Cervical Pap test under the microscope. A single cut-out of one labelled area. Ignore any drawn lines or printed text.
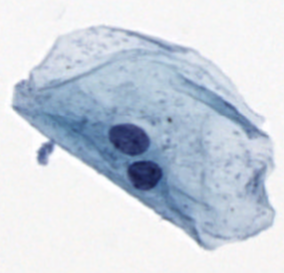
{"finding": "intermediate squamous cell(s)", "category": "normal cellular component"}